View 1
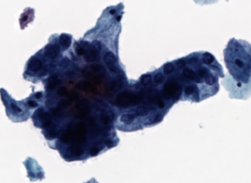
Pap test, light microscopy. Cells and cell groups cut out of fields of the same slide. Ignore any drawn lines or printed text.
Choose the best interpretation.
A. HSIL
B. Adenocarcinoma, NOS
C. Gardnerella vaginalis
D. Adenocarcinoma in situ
A. HSIL
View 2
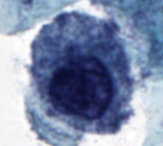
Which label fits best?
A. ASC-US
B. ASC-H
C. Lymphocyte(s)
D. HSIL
B. ASC-H
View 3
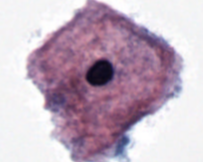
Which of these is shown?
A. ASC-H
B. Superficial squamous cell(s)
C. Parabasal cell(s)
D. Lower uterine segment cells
B. Superficial squamous cell(s)